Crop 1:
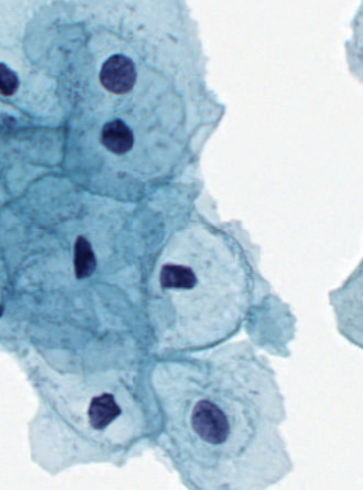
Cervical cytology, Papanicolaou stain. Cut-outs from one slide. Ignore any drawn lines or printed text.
Intermediate squamous cell(s).
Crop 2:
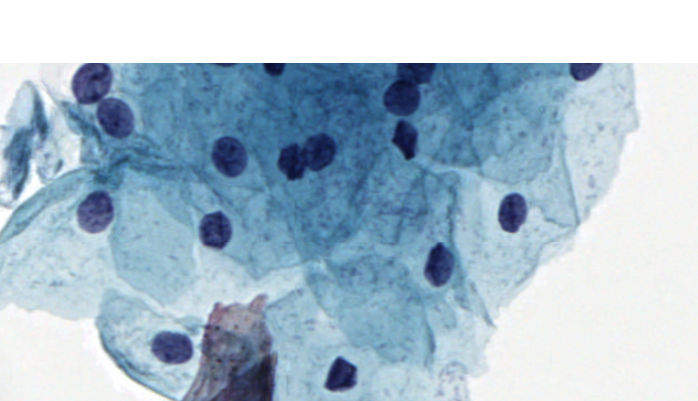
The finding here is intermediate squamous cell(s).
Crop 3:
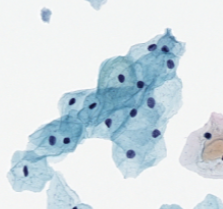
Interpretation: intermediate squamous cell(s).
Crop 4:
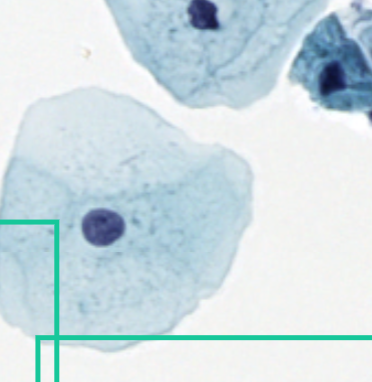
The finding here is intermediate squamous cell(s).
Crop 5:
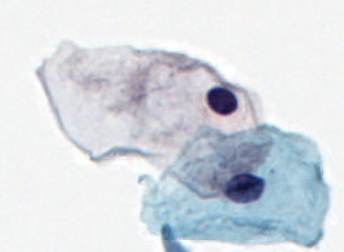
The finding here is intermediate squamous cell(s).